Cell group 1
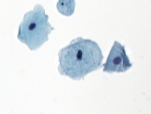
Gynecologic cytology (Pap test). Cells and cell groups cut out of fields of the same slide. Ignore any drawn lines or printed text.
Interpretation: intermediate squamous cell(s).
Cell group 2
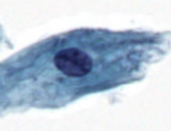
Intermediate squamous cell(s). Category: normal cellular component.
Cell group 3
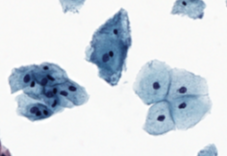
Seen here: intermediate squamous cell(s) (category: normal cellular component).
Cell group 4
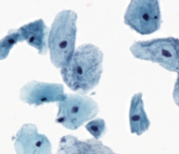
Interpretation: intermediate squamous cell(s).
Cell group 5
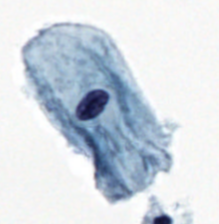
Interpretation: intermediate squamous cell(s).
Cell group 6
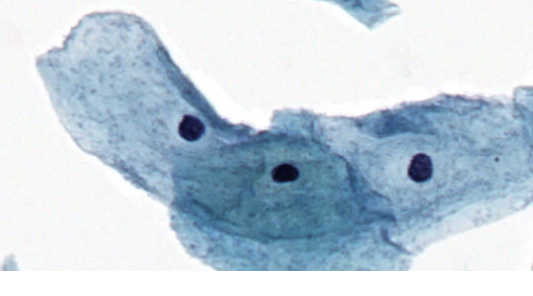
Intermediate squamous cell(s). Category: normal cellular component.